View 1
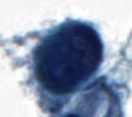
Cervical Pap test under the microscope.
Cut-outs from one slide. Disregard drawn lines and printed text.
Interpretation: atypical squamous cells, cannot exclude HSIL (ASC-H).
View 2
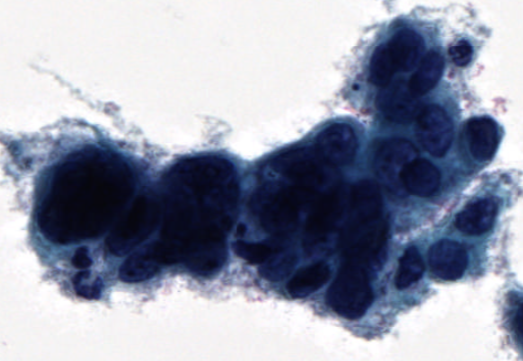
Atypical squamous cells, cannot exclude HSIL (ASC-H).
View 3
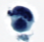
This shows HSIL.
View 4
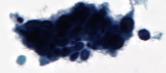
Atypical squamous cells, cannot exclude HSIL (ASC-H).
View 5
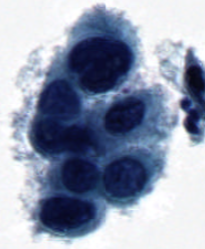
The finding here is HSIL.